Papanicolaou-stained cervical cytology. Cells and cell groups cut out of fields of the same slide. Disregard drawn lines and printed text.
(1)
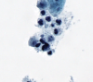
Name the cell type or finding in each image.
Seen here: Trichomonas vaginalis (category: organism).
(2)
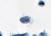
Seen here: Trichomonas vaginalis (category: organism).
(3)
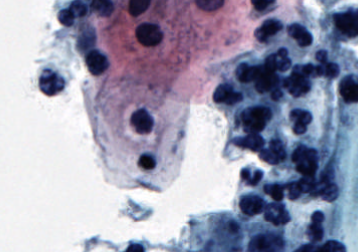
Interpretation: squamous cell(s) with a perinuclear halo.
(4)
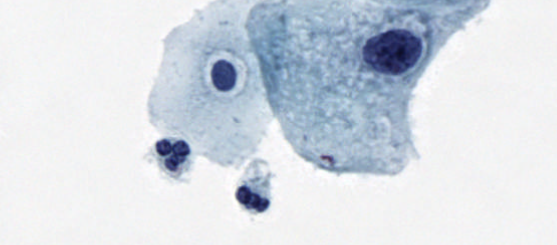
The finding here is squamous cell(s) with a perinuclear halo.
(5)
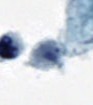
Trichomonas vaginalis. Category: organism.
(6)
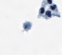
Read as Trichomonas vaginalis.